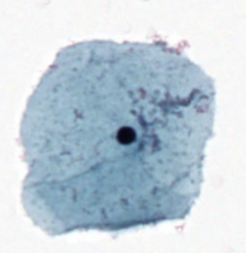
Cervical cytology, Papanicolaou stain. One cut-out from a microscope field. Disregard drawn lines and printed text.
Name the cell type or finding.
Seen here: intermediate squamous cell(s) (category: normal cellular component).